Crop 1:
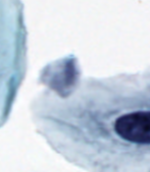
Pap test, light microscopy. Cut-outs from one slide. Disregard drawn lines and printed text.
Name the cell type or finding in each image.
This shows Trichomonas vaginalis.
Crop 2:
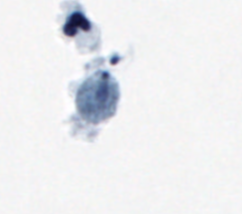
Trichomonas vaginalis.
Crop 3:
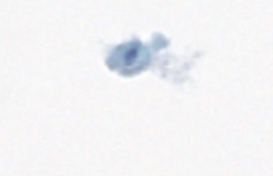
The finding here is Trichomonas vaginalis.
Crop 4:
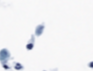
This shows Trichomonas vaginalis.
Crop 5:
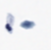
The finding here is Trichomonas vaginalis.
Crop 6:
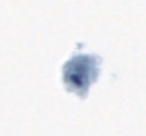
Read as Trichomonas vaginalis.